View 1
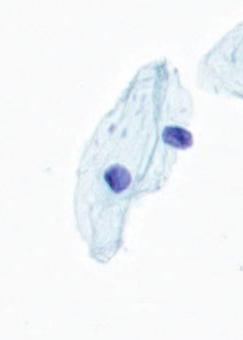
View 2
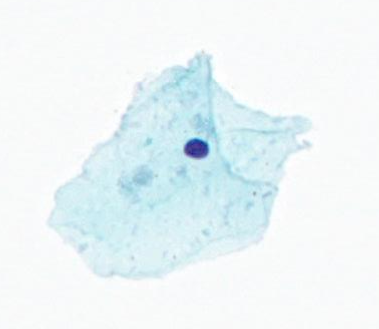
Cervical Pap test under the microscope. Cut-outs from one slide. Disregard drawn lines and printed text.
{"view_1": "superficial squamous cell(s)", "view_2": "superficial squamous cell(s)"}